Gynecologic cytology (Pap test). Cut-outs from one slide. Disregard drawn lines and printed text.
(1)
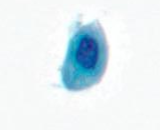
Seen here: squamous metaplasia (category: non-neoplastic finding).
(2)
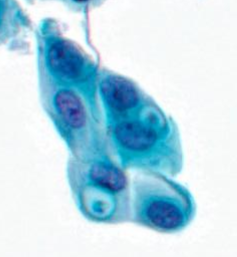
Read as ASC-US.